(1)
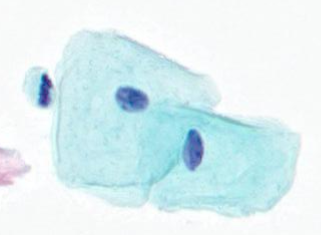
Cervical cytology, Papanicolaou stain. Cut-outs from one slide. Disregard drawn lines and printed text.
Intermediate squamous cell(s).
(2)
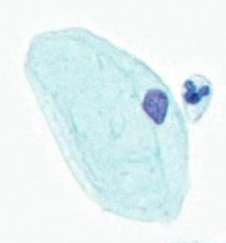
Intermediate squamous cell(s).
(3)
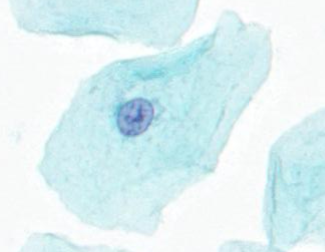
The finding here is intermediate squamous cell(s).
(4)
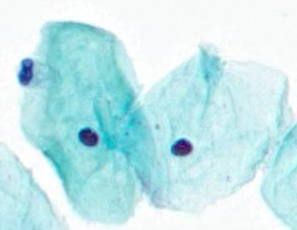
Superficial squamous cell(s).
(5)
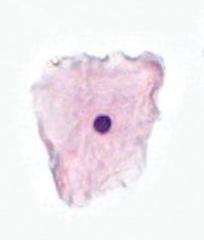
Superficial squamous cell(s). Category: normal cellular component.
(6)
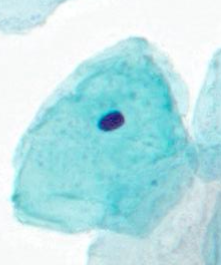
Interpretation: superficial squamous cell(s).
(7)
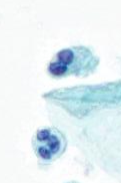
Read as polymorphonuclear neutrophil(s).
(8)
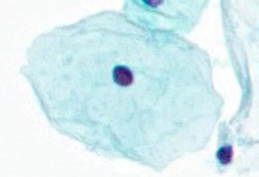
The finding here is superficial squamous cell(s).